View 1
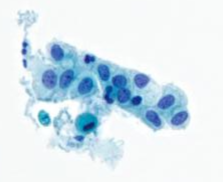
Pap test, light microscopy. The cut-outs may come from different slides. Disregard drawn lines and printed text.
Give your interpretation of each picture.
The finding here is parabasal cell(s).
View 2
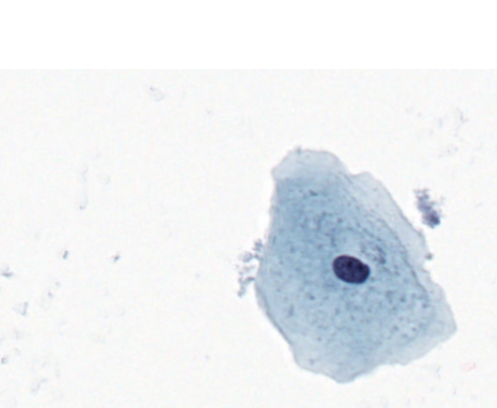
Seen here: intermediate squamous cell(s) (category: normal cellular component).
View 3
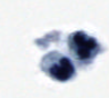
Neutrophil(s).
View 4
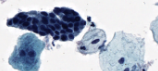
Endocervical glandular cell(s).
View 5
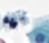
Trichomonas vaginalis.